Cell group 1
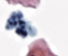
Pap test, light microscopy.
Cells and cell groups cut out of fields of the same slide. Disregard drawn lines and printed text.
{"finding": "Trichomonas vaginalis", "category": "organism"}
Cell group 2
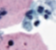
{"finding": "Trichomonas vaginalis", "category": "organism"}
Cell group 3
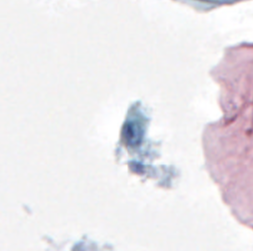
{"finding": "Trichomonas vaginalis", "category": "organism"}
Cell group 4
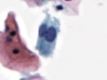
{"finding": "endocervical cell(s)", "category": "normal cellular component"}
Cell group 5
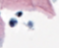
{"finding": "Trichomonas vaginalis", "category": "organism"}